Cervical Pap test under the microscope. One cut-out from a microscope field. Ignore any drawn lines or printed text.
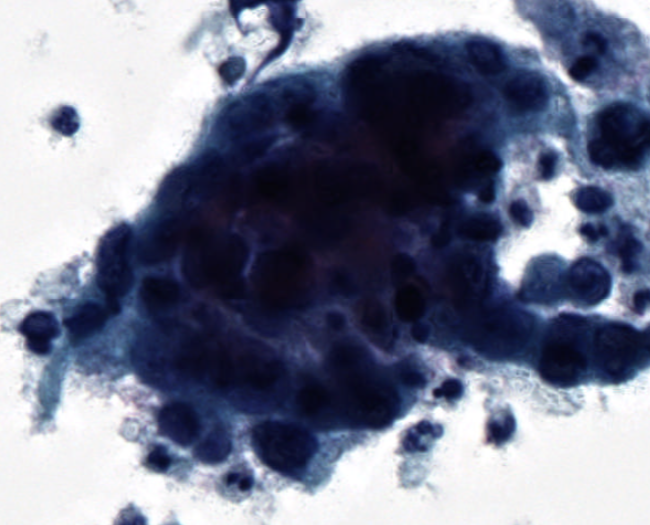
{"finding": "ASC-H", "category": "epithelial cell abnormality, squamous"}